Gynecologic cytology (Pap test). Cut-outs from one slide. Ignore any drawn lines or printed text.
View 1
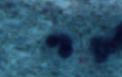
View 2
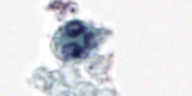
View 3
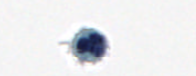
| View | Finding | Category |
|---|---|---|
| 1 | polymorphonuclear neutrophil(s) | - |
| 2 | polymorphonuclear neutrophil(s) | - |
| 3 | polymorphonuclear neutrophil(s) | - |